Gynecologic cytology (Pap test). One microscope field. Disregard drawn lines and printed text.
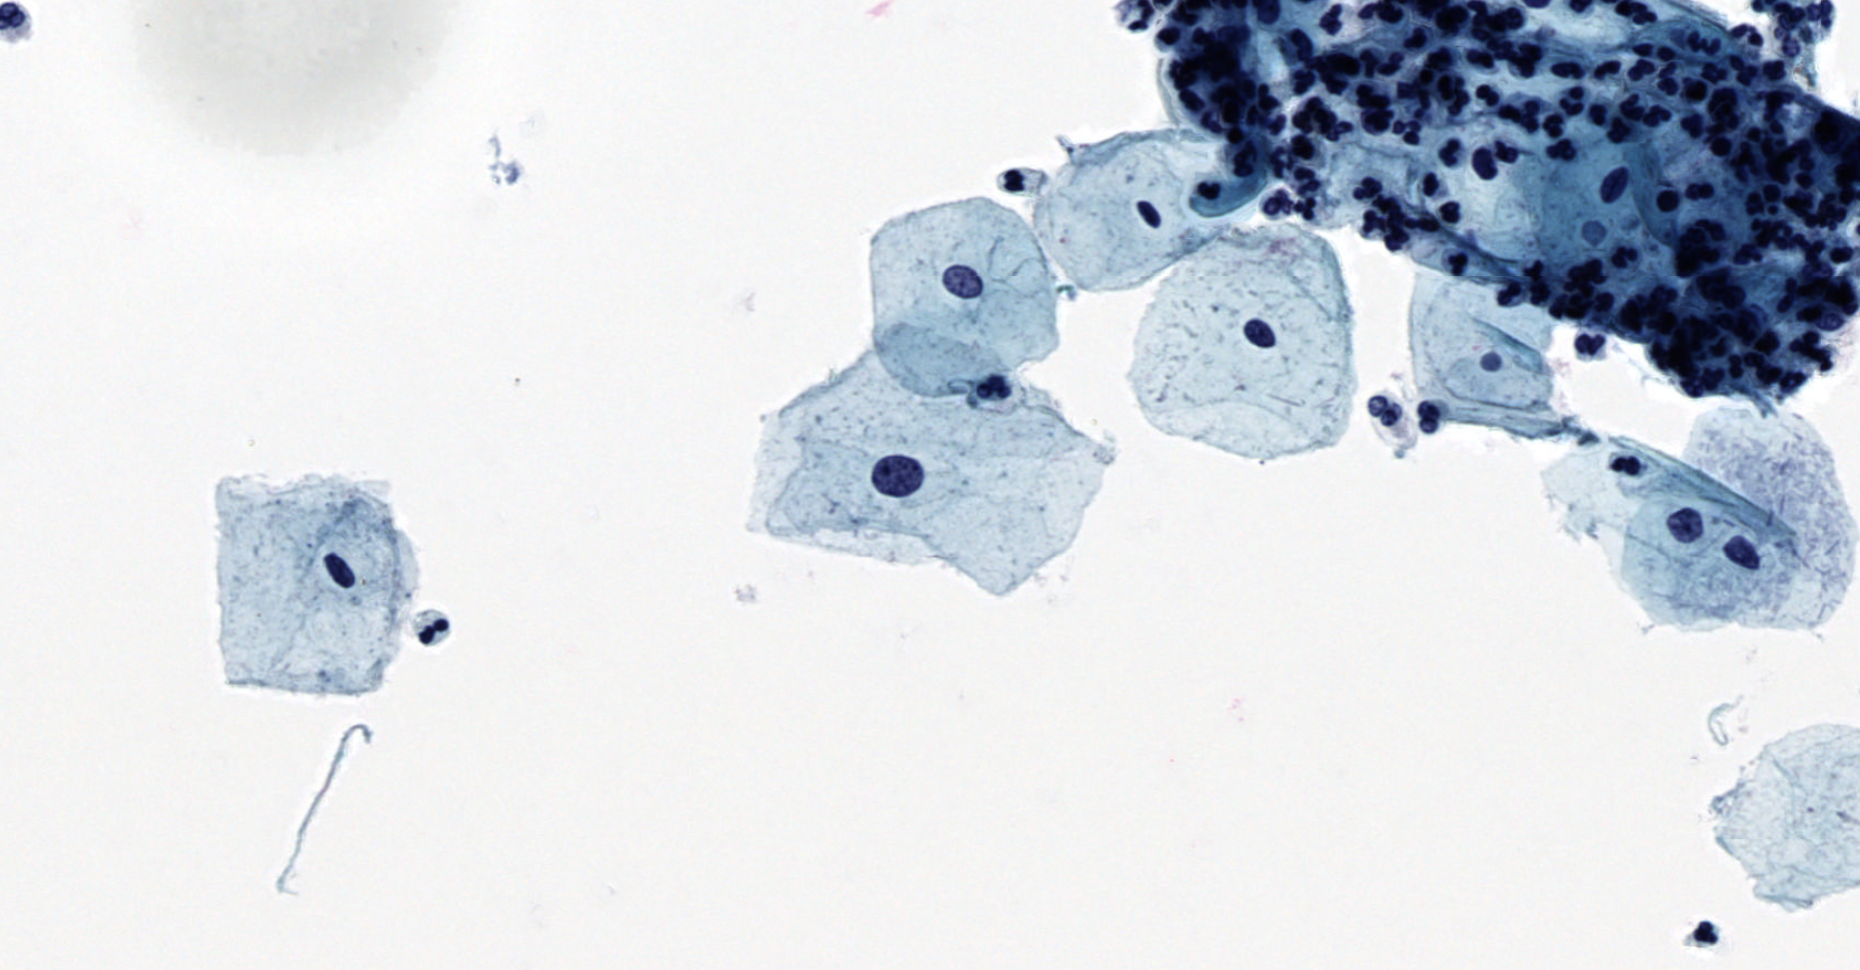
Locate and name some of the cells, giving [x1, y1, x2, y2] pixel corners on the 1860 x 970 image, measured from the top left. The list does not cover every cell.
Superficial squamous cell(s) at [216, 462, 529, 770]
Intermediate squamous cell(s) at [830, 158, 1112, 372]
Polymorphonuclear neutrophil(s) at [1119, 0, 1860, 377]
Intermediate squamous cell(s) at [1602, 386, 1860, 674]